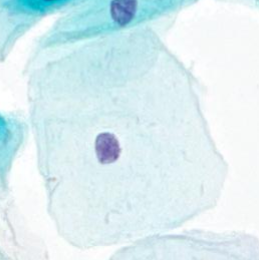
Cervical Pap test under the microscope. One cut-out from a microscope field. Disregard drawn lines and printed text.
Finding: intermediate squamous cell(s)
Category: normal cellular component